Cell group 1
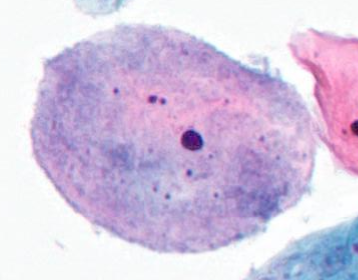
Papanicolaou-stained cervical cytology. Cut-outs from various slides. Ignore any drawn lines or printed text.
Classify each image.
Interpretation: Gardnerella vaginalis (shift in flora suggestive of bacterial vaginosis).
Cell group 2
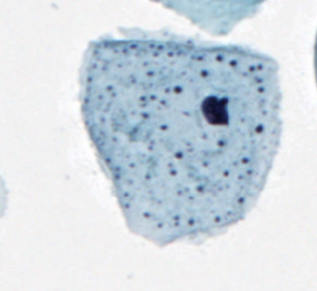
Superficial squamous cell(s).
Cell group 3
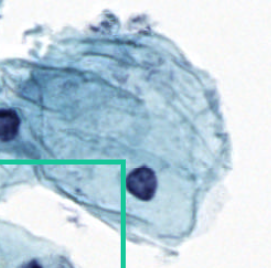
Interpretation: intermediate squamous cell(s).
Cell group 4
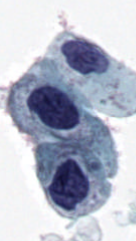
Interpretation: atypical glandular cells, NOS.